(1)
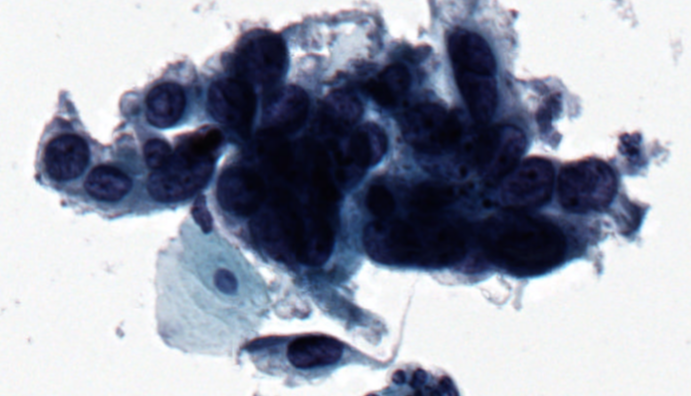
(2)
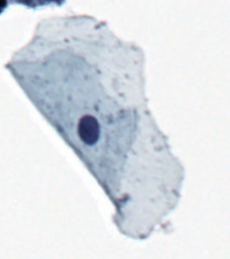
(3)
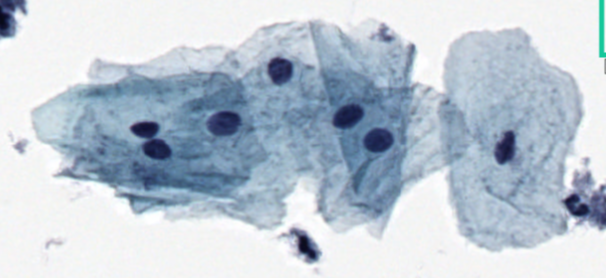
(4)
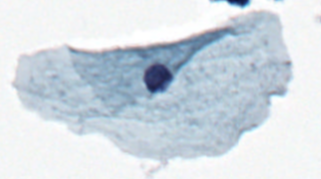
Cervical Pap test under the microscope.
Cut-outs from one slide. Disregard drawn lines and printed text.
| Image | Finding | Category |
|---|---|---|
| 1 | endocervical glandular cell(s) | normal cellular component |
| 2 | intermediate squamous cell(s) | normal cellular component |
| 3 | intermediate squamous cell(s) | normal cellular component |
| 4 | superficial squamous cell(s) | normal cellular component |